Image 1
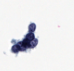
Cervical Pap test under the microscope.
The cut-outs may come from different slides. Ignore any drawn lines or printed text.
Interpretation: high-grade squamous intraepithelial lesion (HSIL).
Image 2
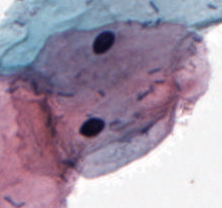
Superficial squamous cell(s). Category: normal cellular component.
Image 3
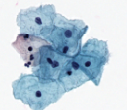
Intermediate squamous cell(s).
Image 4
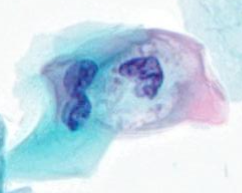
Seen here: ASC-US (category: epithelial cell abnormality, squamous).
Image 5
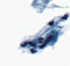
Neutrophil(s).
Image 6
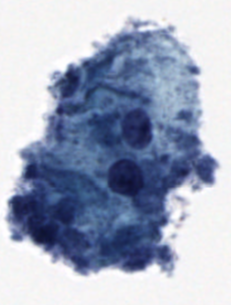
Gardnerella vaginalis (shift in flora suggestive of bacterial vaginosis). Category: organism.
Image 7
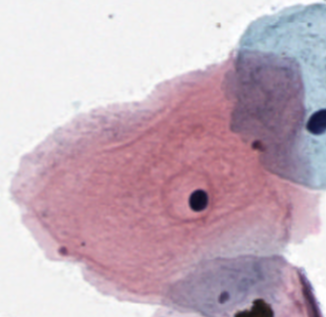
Seen here: superficial squamous cell(s) (category: normal cellular component).
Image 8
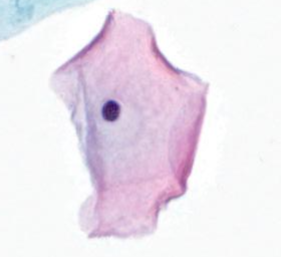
Superficial squamous cell(s). Category: normal cellular component.